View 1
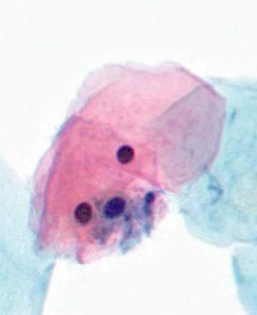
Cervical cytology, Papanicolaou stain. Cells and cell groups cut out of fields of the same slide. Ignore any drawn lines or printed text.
{"finding": "superficial squamous cell(s)", "category": "normal cellular component"}
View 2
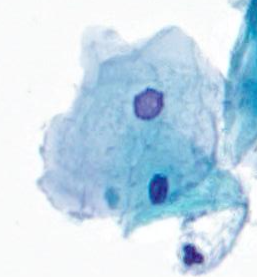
{"finding": "intermediate squamous cell(s)", "category": "normal cellular component"}
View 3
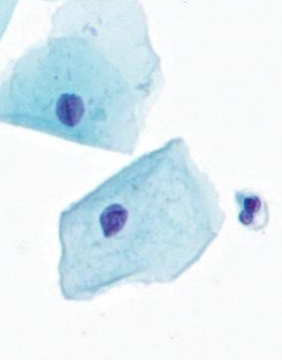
{"finding": "intermediate squamous cell(s)", "category": "normal cellular component"}
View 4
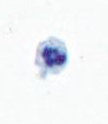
{"finding": "neutrophil(s)"}
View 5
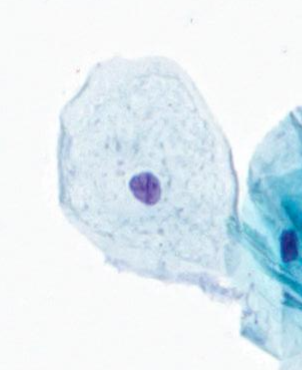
{"finding": "intermediate squamous cell(s)", "category": "normal cellular component"}
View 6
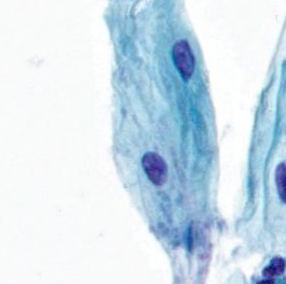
{"finding": "intermediate squamous cell(s)", "category": "normal cellular component"}
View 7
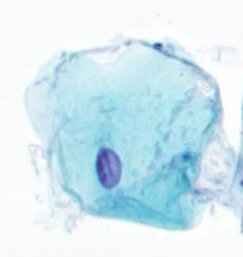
{"finding": "intermediate squamous cell(s)", "category": "normal cellular component"}
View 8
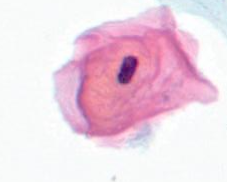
{"finding": "superficial squamous cell(s)", "category": "normal cellular component"}